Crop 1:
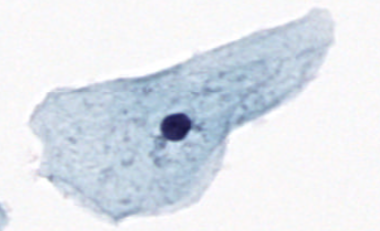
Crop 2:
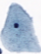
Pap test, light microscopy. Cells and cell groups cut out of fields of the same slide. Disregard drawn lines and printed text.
Crop 1: superficial squamous cell(s)
Crop 2: superficial squamous cell(s)